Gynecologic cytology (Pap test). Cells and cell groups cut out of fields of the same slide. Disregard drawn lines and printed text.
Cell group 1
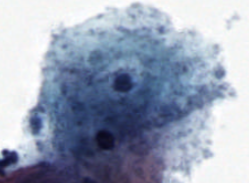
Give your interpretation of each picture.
Gardnerella vaginalis. Category: organism.
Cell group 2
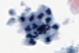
Interpretation: neutrophil(s).
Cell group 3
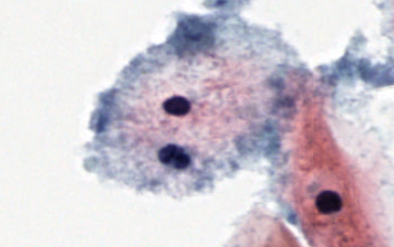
This shows Gardnerella vaginalis.
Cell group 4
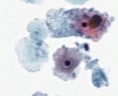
Gardnerella vaginalis. Category: organism.
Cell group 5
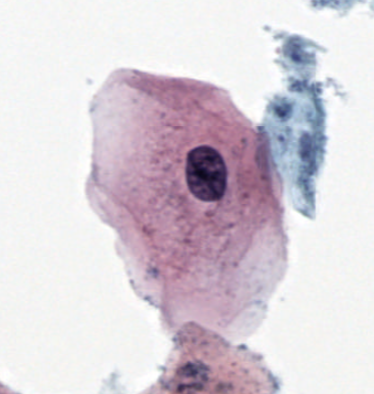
This shows intermediate squamous cell(s).
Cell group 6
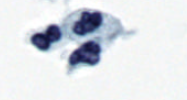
The finding here is neutrophil(s).
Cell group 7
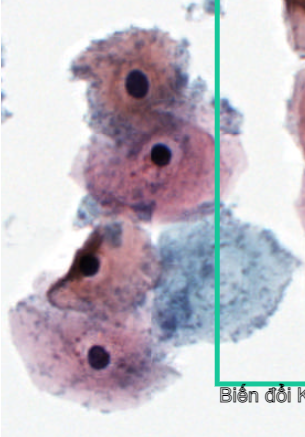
This shows Gardnerella vaginalis.
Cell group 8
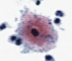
Read as Gardnerella vaginalis.